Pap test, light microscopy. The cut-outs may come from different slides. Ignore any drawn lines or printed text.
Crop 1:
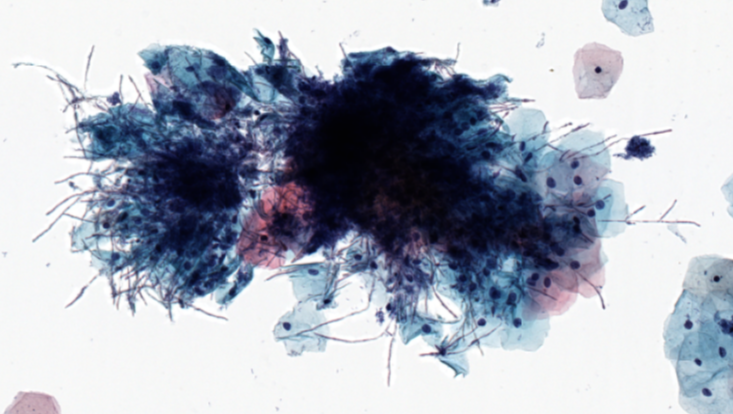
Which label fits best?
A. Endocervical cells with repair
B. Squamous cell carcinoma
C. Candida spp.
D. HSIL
C. Candida spp.
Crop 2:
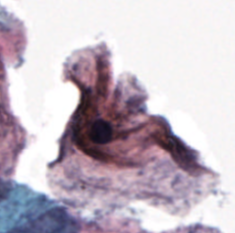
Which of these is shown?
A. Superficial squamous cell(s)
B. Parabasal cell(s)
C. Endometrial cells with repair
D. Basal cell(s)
A. Superficial squamous cell(s)
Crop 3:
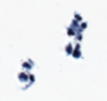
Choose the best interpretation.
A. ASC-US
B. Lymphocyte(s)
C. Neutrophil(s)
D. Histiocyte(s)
C. Neutrophil(s)